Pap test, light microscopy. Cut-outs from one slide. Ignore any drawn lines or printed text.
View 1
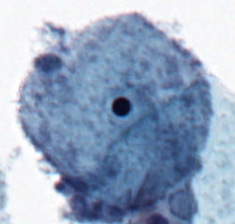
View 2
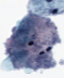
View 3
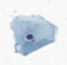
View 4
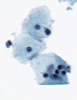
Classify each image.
View 1: Gardnerella vaginalis (shift in flora suggestive of bacterial vaginosis)
View 2: Gardnerella vaginalis (shift in flora suggestive of bacterial vaginosis)
View 3: intermediate squamous cell(s)
View 4: intermediate squamous cell(s)